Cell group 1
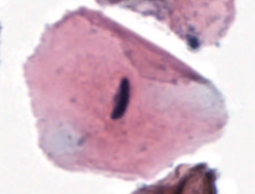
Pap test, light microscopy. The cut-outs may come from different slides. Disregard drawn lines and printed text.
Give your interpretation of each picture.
Superficial squamous cell(s). Category: normal cellular component.
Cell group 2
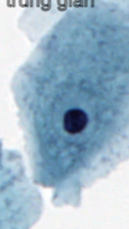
Interpretation: intermediate squamous cell(s).
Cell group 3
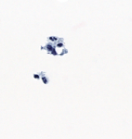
Interpretation: neutrophil(s).
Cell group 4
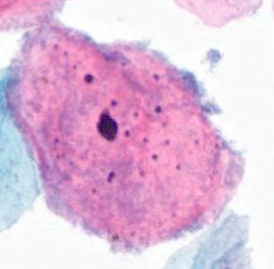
The finding here is superficial squamous cell(s).
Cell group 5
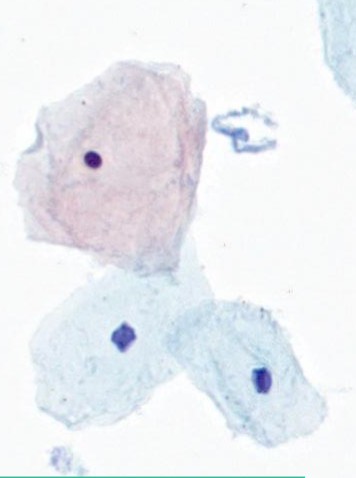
Superficial squamous cell(s). Category: normal cellular component.